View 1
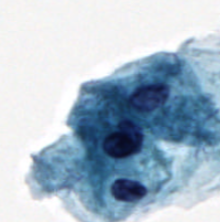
Cervical cytology, Papanicolaou stain.
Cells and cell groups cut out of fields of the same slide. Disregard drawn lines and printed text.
Interpretation: squamous cell(s) with repair.
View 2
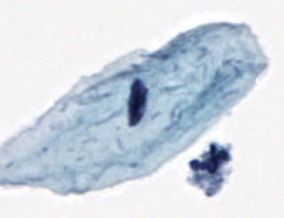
This shows intermediate squamous cell(s).
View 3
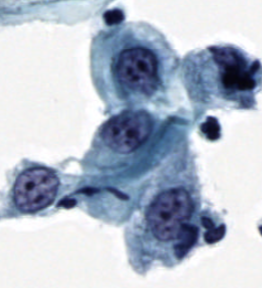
Seen here: squamous cell(s) with repair (category: non-neoplastic finding).
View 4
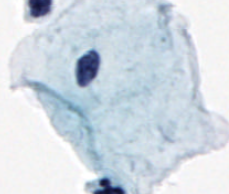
Interpretation: intermediate squamous cell(s).
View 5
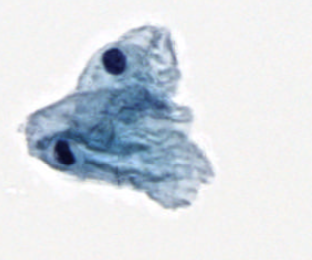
Interpretation: superficial squamous cell(s).
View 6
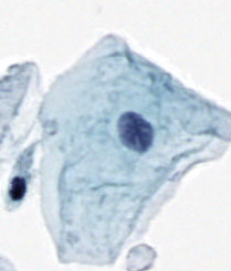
Interpretation: intermediate squamous cell(s).